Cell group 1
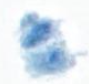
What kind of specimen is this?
Cervical Pap test under the microscope.
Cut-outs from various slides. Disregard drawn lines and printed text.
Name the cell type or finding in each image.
Trichomonas vaginalis.
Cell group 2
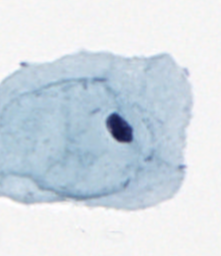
Superficial squamous cell(s).
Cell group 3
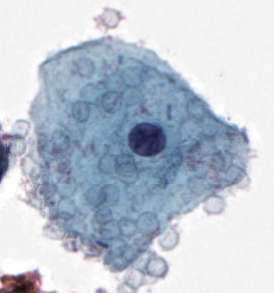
Seen here: intermediate squamous cell(s) (category: normal cellular component).
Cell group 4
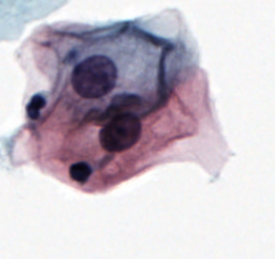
Interpretation: low-grade squamous intraepithelial lesion (LSIL).
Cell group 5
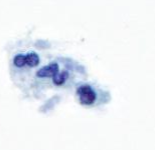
Interpretation: neutrophil(s).
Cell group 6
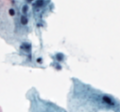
Seen here: Trichomonas vaginalis (category: organism).